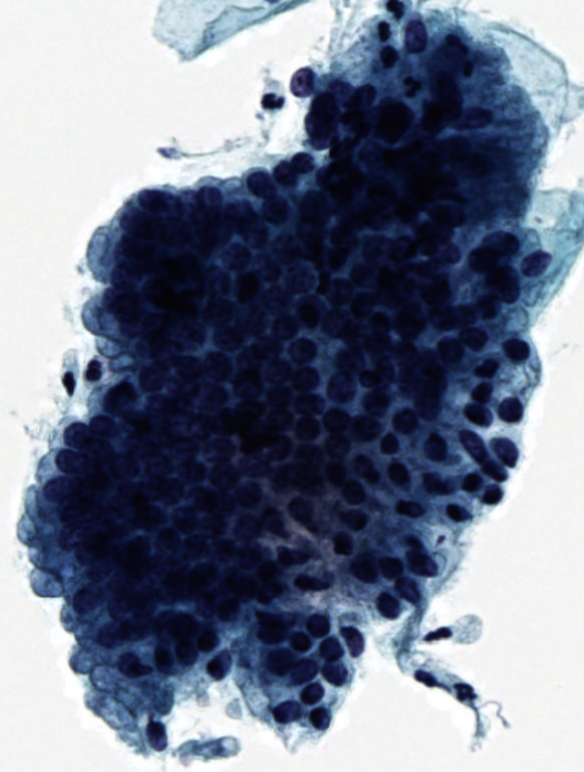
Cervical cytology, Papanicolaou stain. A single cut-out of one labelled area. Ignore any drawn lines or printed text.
Finding: endocervical glandular cell(s)
Category: normal cellular component